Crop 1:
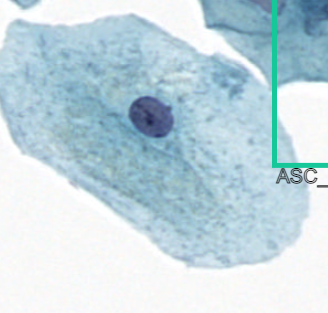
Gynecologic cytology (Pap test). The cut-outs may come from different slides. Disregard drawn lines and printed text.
Read as intermediate squamous cell(s).
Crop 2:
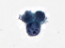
High-grade squamous intraepithelial lesion (HSIL). Category: epithelial cell abnormality, squamous.
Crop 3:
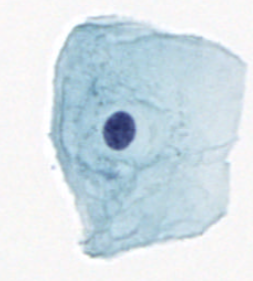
Interpretation: intermediate squamous cell(s).
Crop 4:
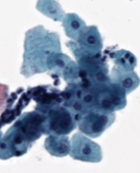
Read as squamous metaplasia.
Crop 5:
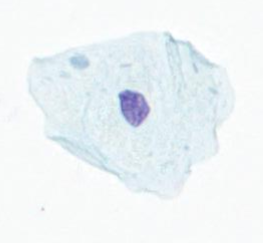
Intermediate squamous cell(s).
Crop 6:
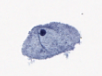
Gardnerella vaginalis. Category: organism.
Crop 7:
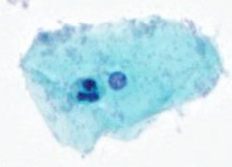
The finding here is superficial squamous cell(s).
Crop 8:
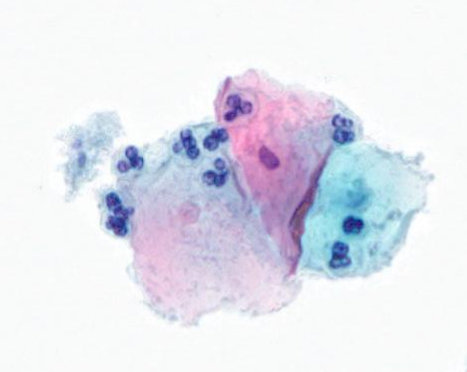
Interpretation: Trichomonas vaginalis.